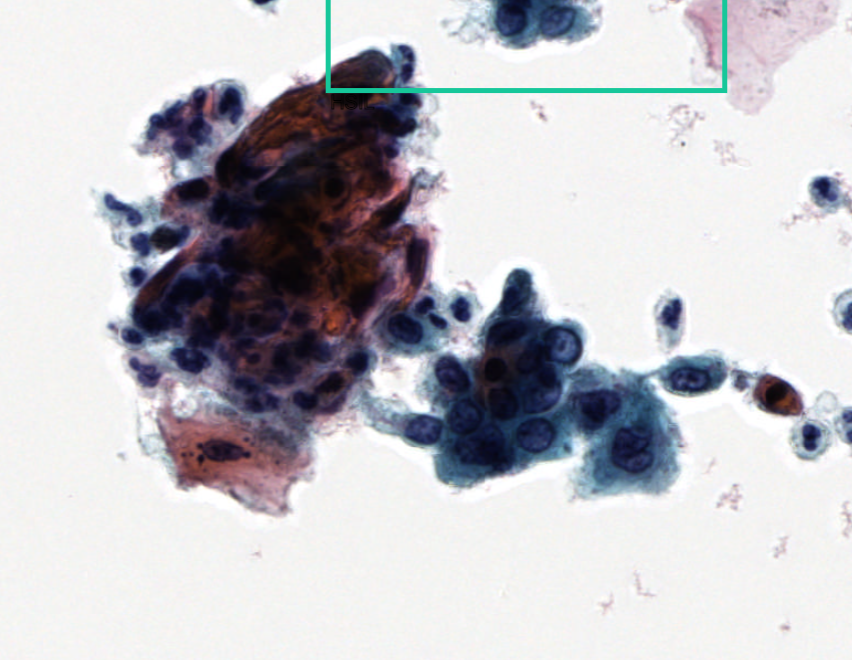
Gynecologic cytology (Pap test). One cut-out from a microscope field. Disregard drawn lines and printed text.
Interpretation: squamous cell carcinoma.